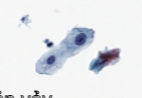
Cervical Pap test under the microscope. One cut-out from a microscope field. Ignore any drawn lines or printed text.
Read as squamous metaplasia.